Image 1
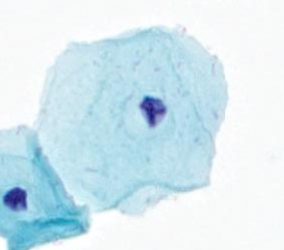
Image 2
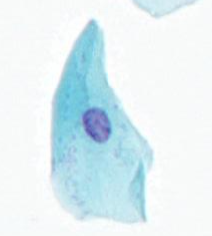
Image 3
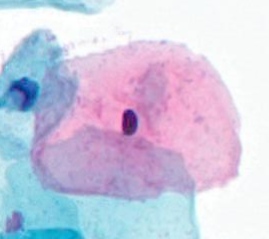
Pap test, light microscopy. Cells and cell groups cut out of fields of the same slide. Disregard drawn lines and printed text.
Image 1: intermediate squamous cell(s)
Image 2: intermediate squamous cell(s)
Image 3: superficial squamous cell(s)